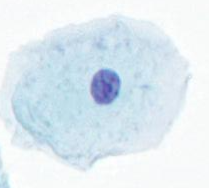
Pap test, light microscopy.
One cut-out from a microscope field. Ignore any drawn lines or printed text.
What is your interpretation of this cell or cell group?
This shows intermediate squamous cell(s).